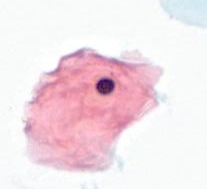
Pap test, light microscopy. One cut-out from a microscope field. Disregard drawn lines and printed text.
Finding: superficial squamous cell(s)
Category: normal cellular component